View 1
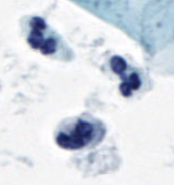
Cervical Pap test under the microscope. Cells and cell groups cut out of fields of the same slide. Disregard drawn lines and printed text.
Finding: polymorphonuclear neutrophil(s)
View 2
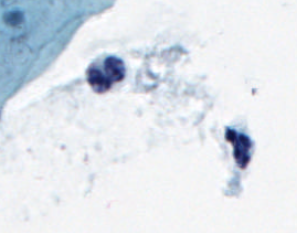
Finding: polymorphonuclear neutrophil(s)
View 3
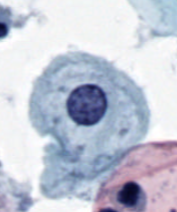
Finding: parabasal cell(s)
Category: normal cellular component
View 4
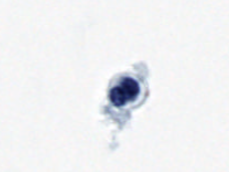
Finding: polymorphonuclear neutrophil(s)
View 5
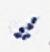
Finding: polymorphonuclear neutrophil(s)
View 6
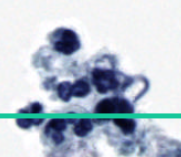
Finding: polymorphonuclear neutrophil(s)
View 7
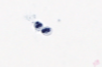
Finding: polymorphonuclear neutrophil(s)
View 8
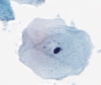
Finding: superficial squamous cell(s)
Category: normal cellular component